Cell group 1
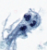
Gynecologic cytology (Pap test).
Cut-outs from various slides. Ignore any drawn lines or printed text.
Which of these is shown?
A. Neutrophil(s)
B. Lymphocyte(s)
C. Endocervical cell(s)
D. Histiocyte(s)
A. Neutrophil(s)
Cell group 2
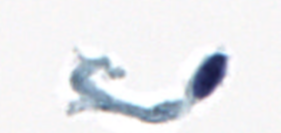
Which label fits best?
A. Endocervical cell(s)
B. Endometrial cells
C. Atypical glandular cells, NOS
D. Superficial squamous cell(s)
A. Endocervical cell(s)
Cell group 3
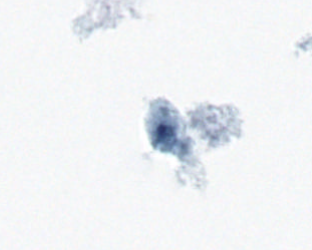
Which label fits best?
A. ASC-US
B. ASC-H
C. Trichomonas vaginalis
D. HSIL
C. Trichomonas vaginalis